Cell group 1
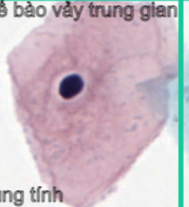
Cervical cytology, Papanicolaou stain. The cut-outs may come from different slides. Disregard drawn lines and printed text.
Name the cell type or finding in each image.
Interpretation: superficial squamous cell(s).
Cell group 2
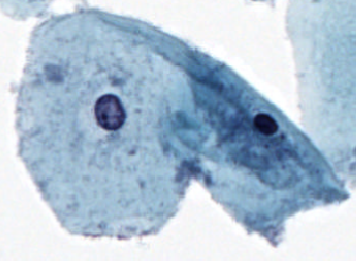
Read as intermediate squamous cell(s).
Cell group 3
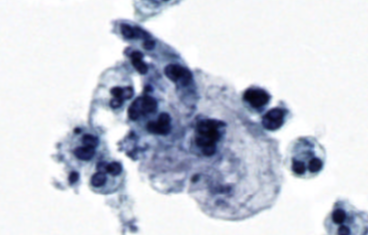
Gardnerella vaginalis. Category: organism.
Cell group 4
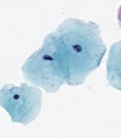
Seen here: intermediate squamous cell(s) (category: normal cellular component).